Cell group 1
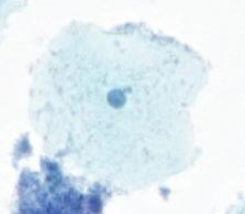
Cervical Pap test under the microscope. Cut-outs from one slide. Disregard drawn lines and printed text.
{"finding": "superficial squamous cell(s)", "category": "normal cellular component"}
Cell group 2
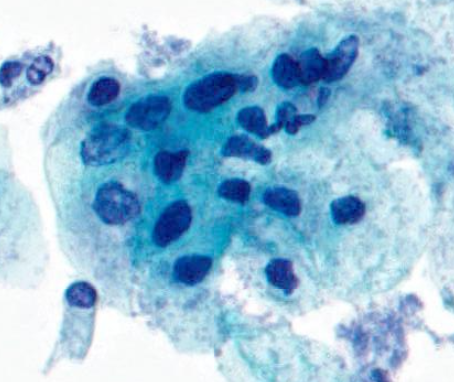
{"finding": "LSIL", "category": "epithelial cell abnormality, squamous"}
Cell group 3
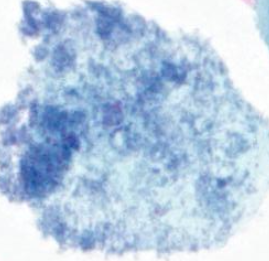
{"finding": "Gardnerella vaginalis", "category": "organism"}
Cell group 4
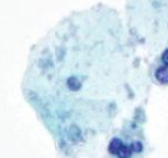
{"finding": "Gardnerella vaginalis", "category": "organism"}
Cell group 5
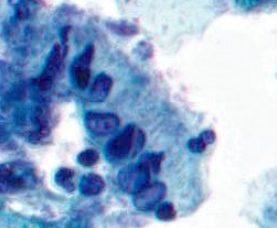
{"finding": "endocervical cell(s)", "category": "normal cellular component"}
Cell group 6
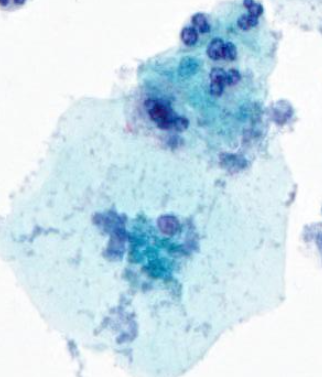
{"finding": "Gardnerella vaginalis", "category": "organism"}